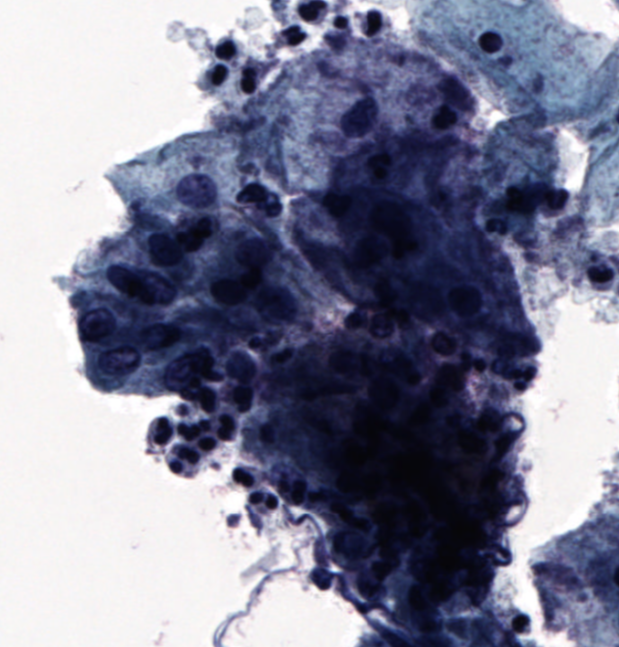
Cervical Pap test under the microscope.
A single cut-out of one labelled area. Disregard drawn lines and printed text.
Squamous cell(s) with repair. Category: non-neoplastic finding.